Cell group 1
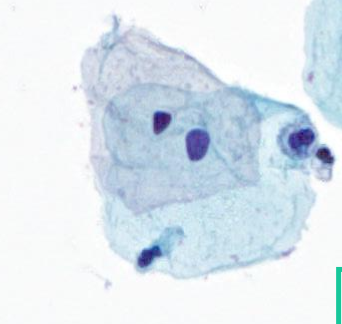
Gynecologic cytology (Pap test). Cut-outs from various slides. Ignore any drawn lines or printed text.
Intermediate squamous cell(s).
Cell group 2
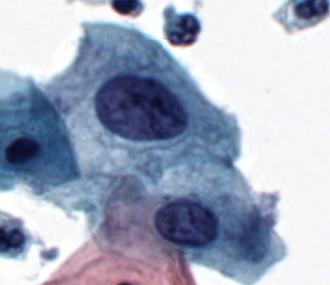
This shows LSIL.
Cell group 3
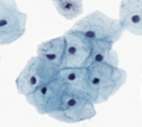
The finding here is superficial squamous cell(s).
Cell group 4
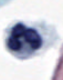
The finding here is polymorphonuclear neutrophil(s).